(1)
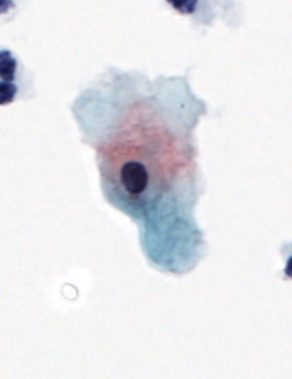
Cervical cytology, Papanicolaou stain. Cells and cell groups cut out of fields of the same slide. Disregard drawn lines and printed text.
Superficial squamous cell(s). Category: normal cellular component.
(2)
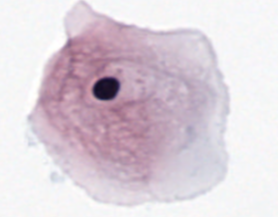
Read as superficial squamous cell(s).
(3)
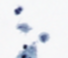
Interpretation: Trichomonas vaginalis.
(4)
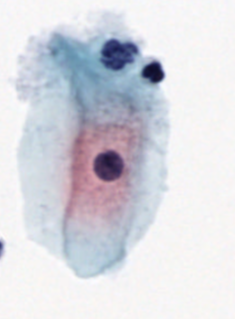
Interpretation: intermediate squamous cell(s).
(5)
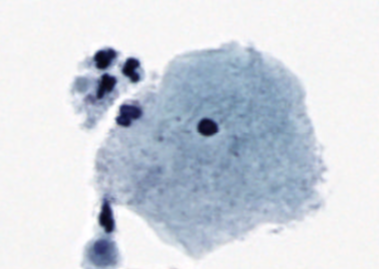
Interpretation: superficial squamous cell(s).
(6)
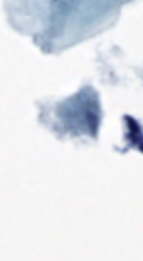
Read as Trichomonas vaginalis.